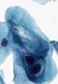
Pap test, light microscopy.
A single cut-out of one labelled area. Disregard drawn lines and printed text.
Read as low-grade squamous intraepithelial lesion (LSIL).